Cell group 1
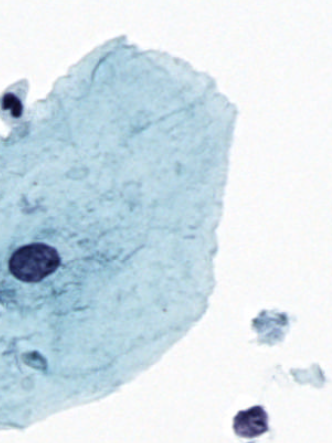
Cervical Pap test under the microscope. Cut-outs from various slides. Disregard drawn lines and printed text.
Read as intermediate squamous cell(s).
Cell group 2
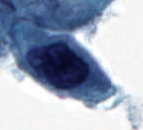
Seen here: HSIL (category: epithelial cell abnormality, squamous).